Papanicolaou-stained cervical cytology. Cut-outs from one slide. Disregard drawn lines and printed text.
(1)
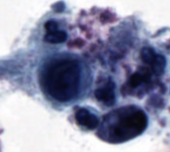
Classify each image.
Seen here: high-grade squamous intraepithelial lesion (HSIL) (category: epithelial cell abnormality, squamous).
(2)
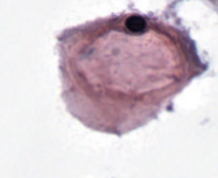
Read as superficial squamous cell(s).
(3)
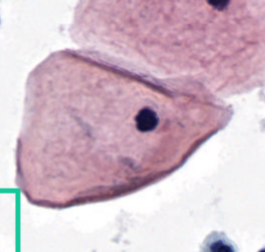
Interpretation: superficial squamous cell(s).
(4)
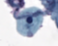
Read as squamous metaplasia.
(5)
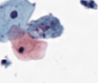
Interpretation: Gardnerella vaginalis.
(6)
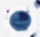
Seen here: squamous metaplasia (category: non-neoplastic finding).